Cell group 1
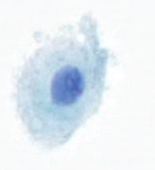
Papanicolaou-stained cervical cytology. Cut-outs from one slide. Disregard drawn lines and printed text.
The finding here is Gardnerella vaginalis (shift in flora suggestive of bacterial vaginosis).
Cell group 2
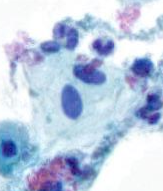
The finding here is intermediate squamous cell(s).